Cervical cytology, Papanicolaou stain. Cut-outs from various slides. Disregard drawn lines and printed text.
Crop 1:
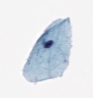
Intermediate squamous cell(s). Category: normal cellular component.
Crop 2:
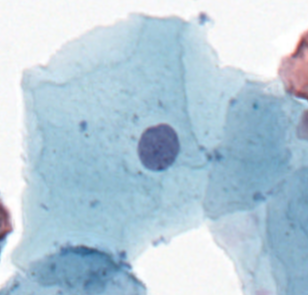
Interpretation: superficial squamous cell(s).
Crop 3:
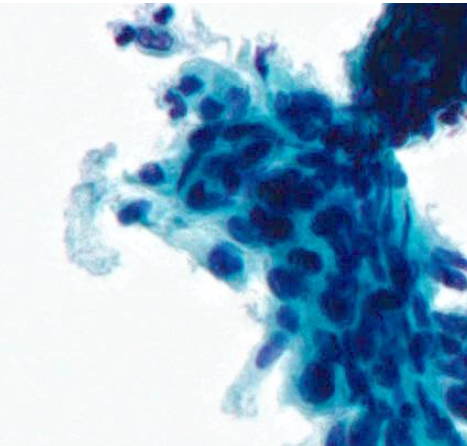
Squamous metaplasia.